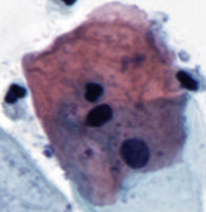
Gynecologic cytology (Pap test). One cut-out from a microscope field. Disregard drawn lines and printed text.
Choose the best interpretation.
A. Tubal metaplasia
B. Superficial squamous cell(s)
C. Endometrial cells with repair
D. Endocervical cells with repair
B. Superficial squamous cell(s)